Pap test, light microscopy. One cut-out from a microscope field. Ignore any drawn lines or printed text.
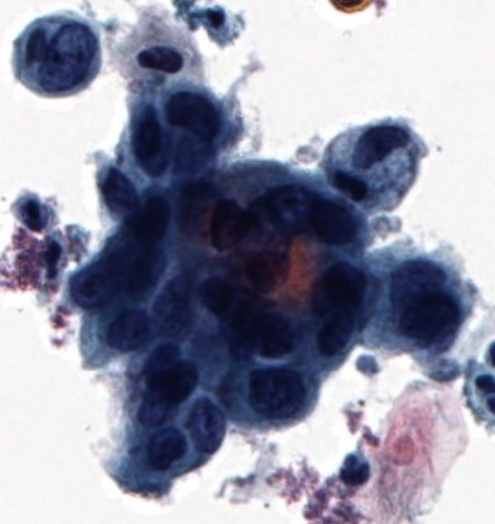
HSIL.